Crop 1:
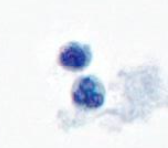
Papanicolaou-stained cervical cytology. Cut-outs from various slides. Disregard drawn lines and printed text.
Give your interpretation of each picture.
This shows neutrophil(s).
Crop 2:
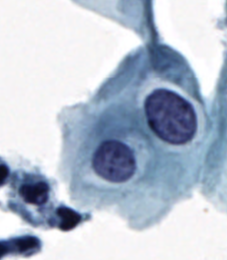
The finding here is LSIL.
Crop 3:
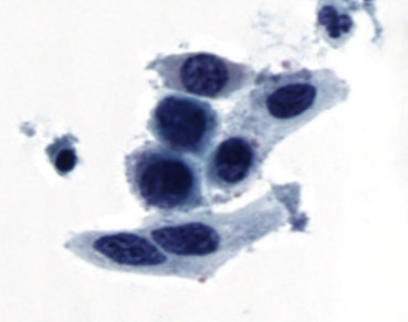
Interpretation: high-grade squamous intraepithelial lesion (HSIL).
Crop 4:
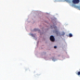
Superficial squamous cell(s). Category: normal cellular component.
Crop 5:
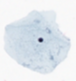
This shows superficial squamous cell(s).